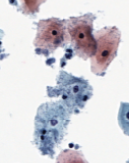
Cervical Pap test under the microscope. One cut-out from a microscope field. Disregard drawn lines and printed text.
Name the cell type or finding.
Read as Gardnerella vaginalis (shift in flora suggestive of bacterial vaginosis).